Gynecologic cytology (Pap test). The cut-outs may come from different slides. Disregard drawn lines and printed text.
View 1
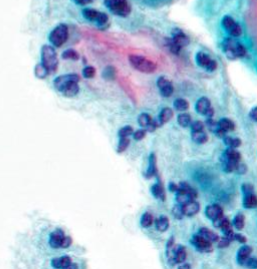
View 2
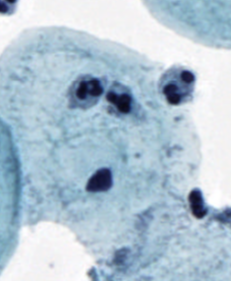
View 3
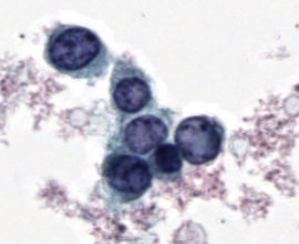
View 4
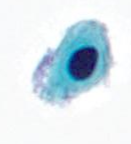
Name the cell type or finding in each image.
View 1: polymorphonuclear neutrophil(s)
View 2: superficial squamous cell(s)
View 3: adenocarcinoma, not otherwise specified
View 4: ASC-US